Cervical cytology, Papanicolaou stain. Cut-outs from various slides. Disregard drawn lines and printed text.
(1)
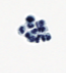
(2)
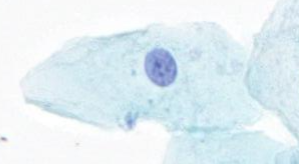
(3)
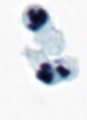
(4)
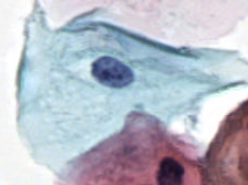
Image 1: polymorphonuclear neutrophil(s)
Image 2: intermediate squamous cell(s)
Image 3: polymorphonuclear neutrophil(s)
Image 4: intermediate squamous cell(s)